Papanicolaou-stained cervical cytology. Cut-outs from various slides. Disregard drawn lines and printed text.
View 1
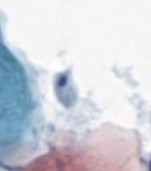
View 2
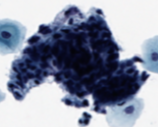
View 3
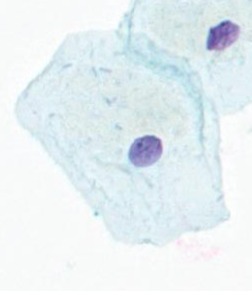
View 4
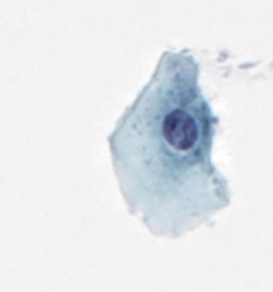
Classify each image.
View 1: Trichomonas vaginalis
View 2: endocervical glandular cell(s)
View 3: intermediate squamous cell(s)
View 4: intermediate squamous cell(s)